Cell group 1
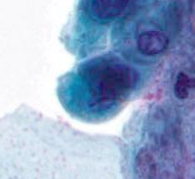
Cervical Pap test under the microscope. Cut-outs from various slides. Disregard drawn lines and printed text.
Finding: cellular changes consistent with herpes simplex virus
Category: organism
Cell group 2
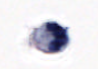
Finding: neutrophil(s)
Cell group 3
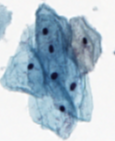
Finding: superficial squamous cell(s)
Category: normal cellular component
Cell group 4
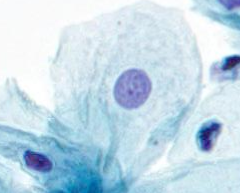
Finding: intermediate squamous cell(s)
Category: normal cellular component